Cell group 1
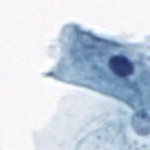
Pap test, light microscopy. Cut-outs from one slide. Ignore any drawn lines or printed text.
Finding: intermediate squamous cell(s)
Category: normal cellular component
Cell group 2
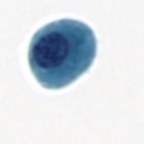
Finding: squamous metaplasia
Category: non-neoplastic finding
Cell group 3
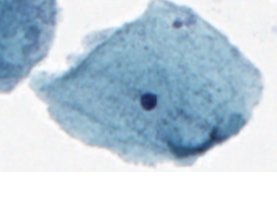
Finding: superficial squamous cell(s)
Category: normal cellular component
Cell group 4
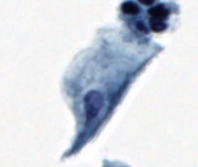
Finding: intermediate squamous cell(s)
Category: normal cellular component